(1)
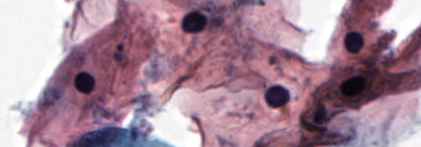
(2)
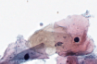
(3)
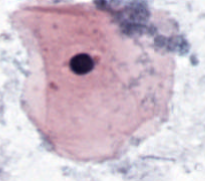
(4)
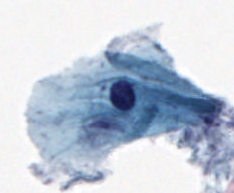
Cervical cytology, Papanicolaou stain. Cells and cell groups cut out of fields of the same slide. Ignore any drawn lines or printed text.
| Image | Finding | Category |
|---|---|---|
| 1 | superficial squamous cell(s) | normal cellular component |
| 2 | keratotic change | non-neoplastic finding |
| 3 | superficial squamous cell(s) | normal cellular component |
| 4 | intermediate squamous cell(s) | normal cellular component |